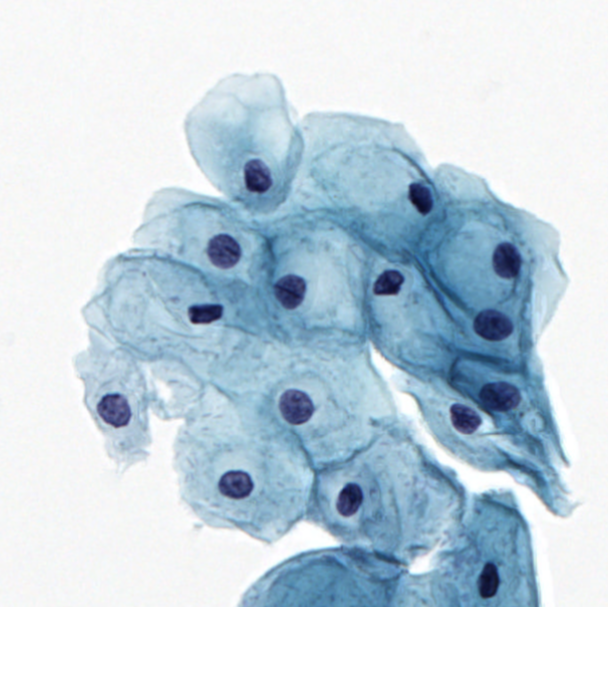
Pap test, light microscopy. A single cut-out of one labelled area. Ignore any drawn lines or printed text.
Finding: intermediate squamous cell(s)
Category: normal cellular component